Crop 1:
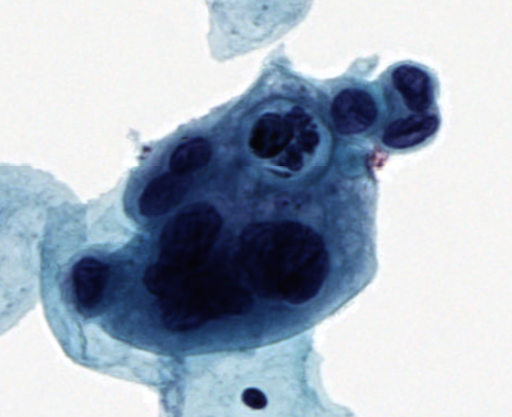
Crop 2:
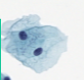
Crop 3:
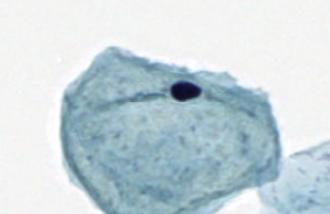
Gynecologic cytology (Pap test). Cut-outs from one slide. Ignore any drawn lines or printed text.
Crop 1: high-grade squamous intraepithelial lesion (HSIL)
Crop 2: intermediate squamous cell(s)
Crop 3: superficial squamous cell(s)